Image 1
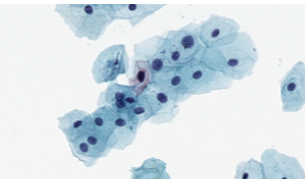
Papanicolaou-stained cervical cytology.
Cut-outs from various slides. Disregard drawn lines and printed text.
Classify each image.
Interpretation: intermediate squamous cell(s).
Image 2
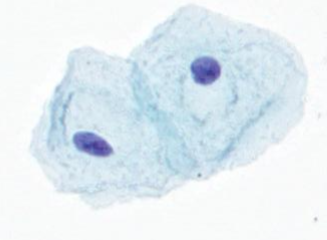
Seen here: intermediate squamous cell(s) (category: normal cellular component).
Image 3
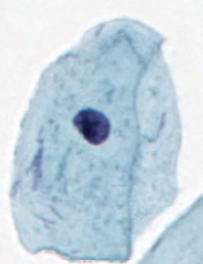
Interpretation: intermediate squamous cell(s).
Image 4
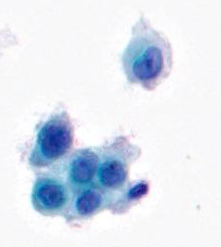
The finding here is HSIL.
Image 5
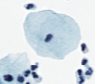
The finding here is intermediate squamous cell(s).